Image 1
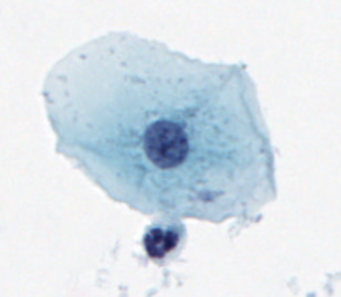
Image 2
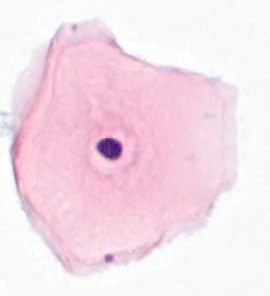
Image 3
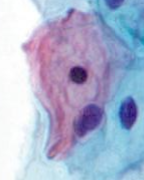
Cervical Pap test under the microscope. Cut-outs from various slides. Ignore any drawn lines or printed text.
Image 1: intermediate squamous cell(s)
Image 2: superficial squamous cell(s)
Image 3: superficial squamous cell(s)